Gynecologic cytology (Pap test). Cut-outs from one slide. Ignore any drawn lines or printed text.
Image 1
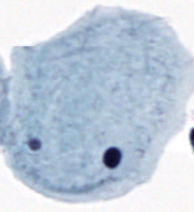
{"finding": "superficial squamous cell(s)", "category": "normal cellular component"}
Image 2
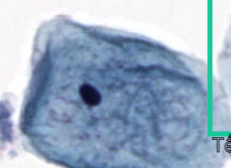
{"finding": "superficial squamous cell(s)", "category": "normal cellular component"}